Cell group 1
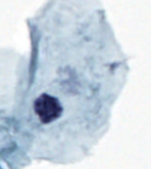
Cervical cytology, Papanicolaou stain.
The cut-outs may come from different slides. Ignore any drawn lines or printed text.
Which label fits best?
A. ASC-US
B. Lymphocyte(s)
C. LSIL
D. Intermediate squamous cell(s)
D. Intermediate squamous cell(s)
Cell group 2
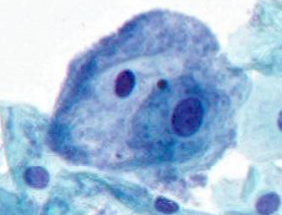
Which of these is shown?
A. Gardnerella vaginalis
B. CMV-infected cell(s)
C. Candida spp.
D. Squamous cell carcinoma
A. Gardnerella vaginalis